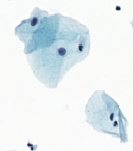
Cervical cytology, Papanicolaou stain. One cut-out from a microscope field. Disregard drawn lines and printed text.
Superficial squamous cell(s). Category: normal cellular component.